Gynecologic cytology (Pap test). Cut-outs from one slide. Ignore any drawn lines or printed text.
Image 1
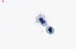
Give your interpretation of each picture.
Polymorphonuclear neutrophil(s).
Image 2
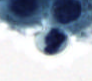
Read as polymorphonuclear neutrophil(s).
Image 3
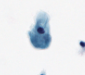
Squamous metaplasia. Category: non-neoplastic finding.
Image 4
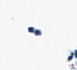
Polymorphonuclear neutrophil(s).
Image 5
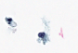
Read as polymorphonuclear neutrophil(s).